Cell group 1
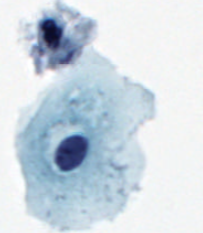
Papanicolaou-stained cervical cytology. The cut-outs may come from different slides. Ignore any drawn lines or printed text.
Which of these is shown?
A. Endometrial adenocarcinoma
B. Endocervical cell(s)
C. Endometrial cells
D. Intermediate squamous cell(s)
D. Intermediate squamous cell(s)
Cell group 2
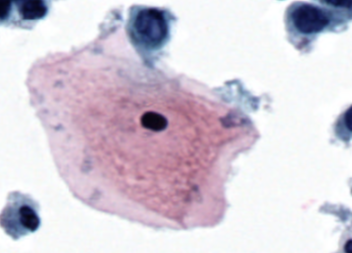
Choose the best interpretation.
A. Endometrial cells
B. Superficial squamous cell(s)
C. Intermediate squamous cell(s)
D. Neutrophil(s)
B. Superficial squamous cell(s)
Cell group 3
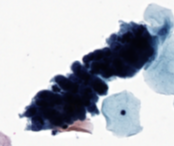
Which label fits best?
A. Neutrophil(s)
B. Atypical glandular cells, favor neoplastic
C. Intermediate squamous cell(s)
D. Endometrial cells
B. Atypical glandular cells, favor neoplastic